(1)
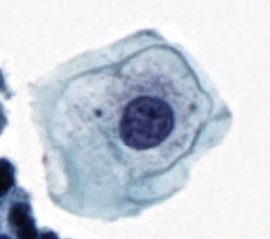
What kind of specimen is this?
Papanicolaou-stained cervical cytology.
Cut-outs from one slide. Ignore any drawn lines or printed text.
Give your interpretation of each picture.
Read as LSIL.
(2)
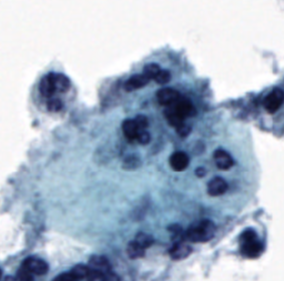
Seen here: shift in flora suggestive of bacterial vaginosis (category: organism).
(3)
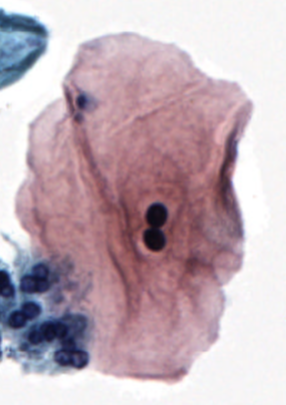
Superficial squamous cell(s). Category: normal cellular component.
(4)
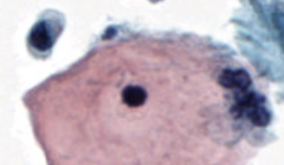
The finding here is superficial squamous cell(s).
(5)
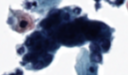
Endocervical glandular cell(s). Category: normal cellular component.
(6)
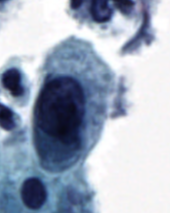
The finding here is ASC-US.
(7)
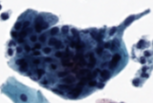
Endocervical glandular cell(s). Category: normal cellular component.
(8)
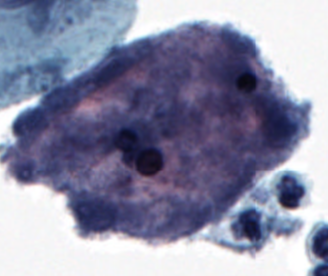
Shift in flora suggestive of bacterial vaginosis. Category: organism.